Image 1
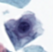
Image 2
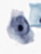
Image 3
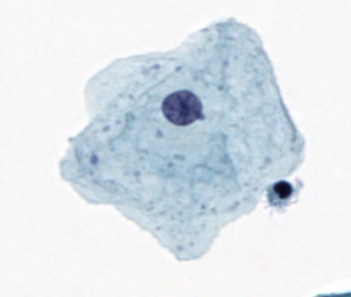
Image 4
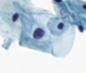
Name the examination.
Cervical cytology, Papanicolaou stain.
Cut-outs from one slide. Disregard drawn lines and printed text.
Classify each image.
Image 1: low-grade squamous intraepithelial lesion (LSIL)
Image 2: ASC-US
Image 3: intermediate squamous cell(s)
Image 4: ASC-US